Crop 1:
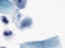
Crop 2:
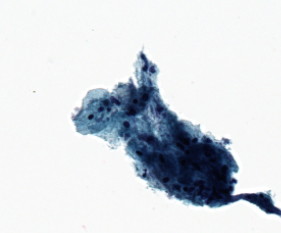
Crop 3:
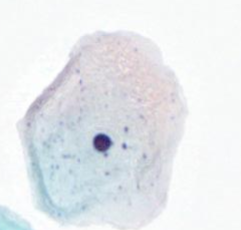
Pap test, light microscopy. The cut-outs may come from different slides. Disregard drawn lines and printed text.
Crop 1: Trichomonas vaginalis
Crop 2: intermediate squamous cell(s)
Crop 3: superficial squamous cell(s)